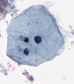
Papanicolaou-stained cervical cytology.
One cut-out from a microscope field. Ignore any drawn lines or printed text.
Seen here: intermediate squamous cell(s) (category: normal cellular component).